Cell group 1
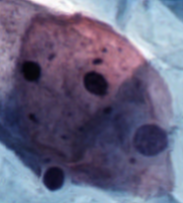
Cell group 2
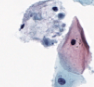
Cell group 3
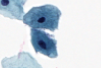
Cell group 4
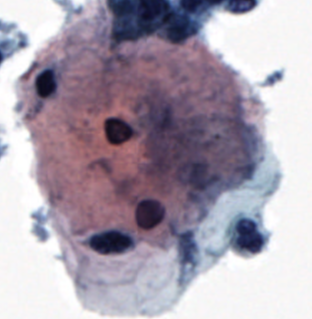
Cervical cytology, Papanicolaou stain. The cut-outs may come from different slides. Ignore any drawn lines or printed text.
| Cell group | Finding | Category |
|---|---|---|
| 1 | superficial squamous cell(s) | normal cellular component |
| 2 | Trichomonas vaginalis | organism |
| 3 | squamous metaplasia | non-neoplastic finding |
| 4 | superficial squamous cell(s) | normal cellular component |